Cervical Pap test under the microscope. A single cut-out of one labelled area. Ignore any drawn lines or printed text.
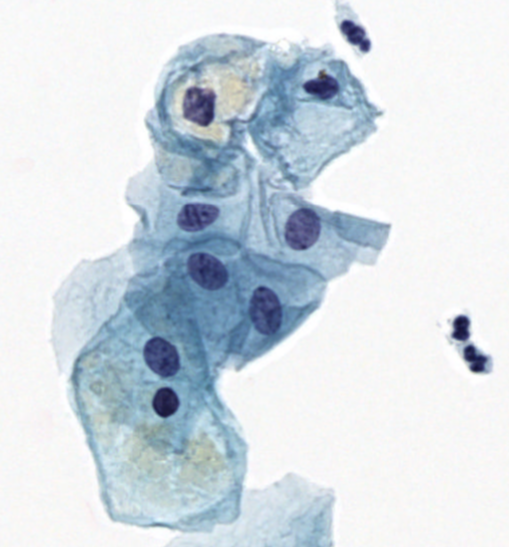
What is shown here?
Interpretation: atypical squamous cells of undetermined significance (ASC-US).